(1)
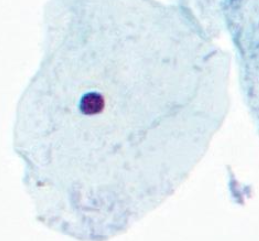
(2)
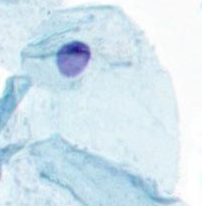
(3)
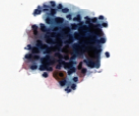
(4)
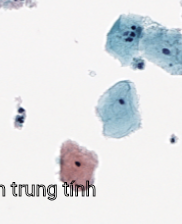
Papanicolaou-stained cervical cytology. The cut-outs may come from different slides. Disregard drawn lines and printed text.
Image 1: superficial squamous cell(s)
Image 2: intermediate squamous cell(s)
Image 3: ASC-H
Image 4: superficial squamous cell(s)